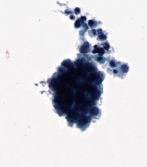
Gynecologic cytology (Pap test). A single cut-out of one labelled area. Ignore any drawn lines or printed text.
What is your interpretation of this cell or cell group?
Read as parabasal cell(s).